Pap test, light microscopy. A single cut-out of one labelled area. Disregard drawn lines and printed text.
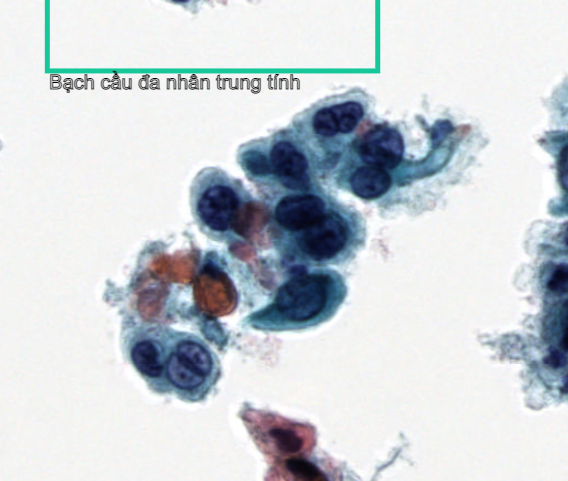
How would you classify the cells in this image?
Interpretation: high-grade squamous intraepithelial lesion (HSIL).